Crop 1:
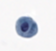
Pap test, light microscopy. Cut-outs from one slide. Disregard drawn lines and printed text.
{"finding": "squamous metaplasia", "category": "non-neoplastic finding"}
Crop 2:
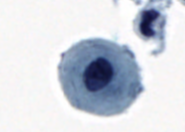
{"finding": "squamous metaplasia", "category": "non-neoplastic finding"}
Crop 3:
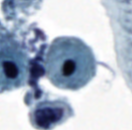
{"finding": "squamous metaplasia", "category": "non-neoplastic finding"}
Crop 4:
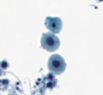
{"finding": "squamous metaplasia", "category": "non-neoplastic finding"}